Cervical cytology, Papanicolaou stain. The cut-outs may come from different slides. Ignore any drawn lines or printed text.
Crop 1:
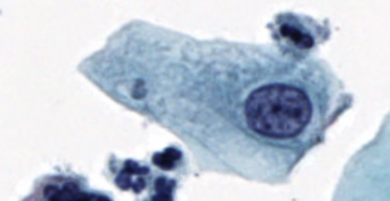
Finding: atypical squamous cells of undetermined significance (ASC-US)
Category: epithelial cell abnormality, squamous
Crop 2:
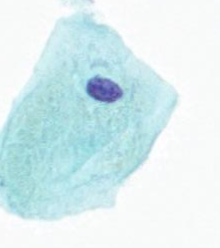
Finding: intermediate squamous cell(s)
Category: normal cellular component
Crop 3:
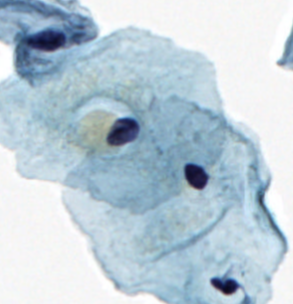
Finding: intermediate squamous cell(s)
Category: normal cellular component
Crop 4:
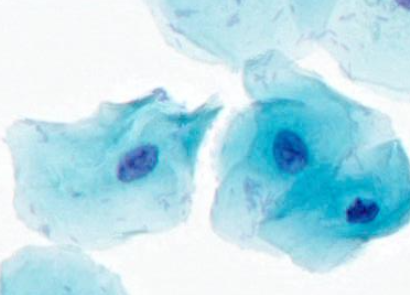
Finding: intermediate squamous cell(s)
Category: normal cellular component
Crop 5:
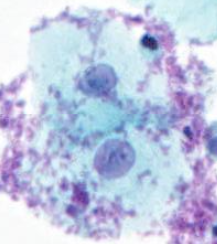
Finding: shift in flora suggestive of bacterial vaginosis
Category: organism